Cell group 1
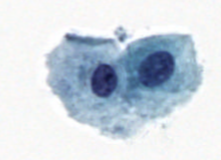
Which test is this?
Pap test, light microscopy.
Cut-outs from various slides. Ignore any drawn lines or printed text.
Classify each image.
Intermediate squamous cell(s).
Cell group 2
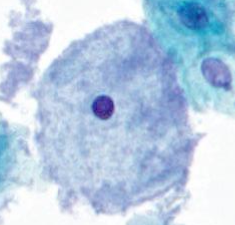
The finding here is Gardnerella vaginalis (shift in flora suggestive of bacterial vaginosis).
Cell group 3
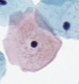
Read as superficial squamous cell(s).
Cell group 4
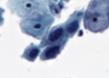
This shows ASC-H.